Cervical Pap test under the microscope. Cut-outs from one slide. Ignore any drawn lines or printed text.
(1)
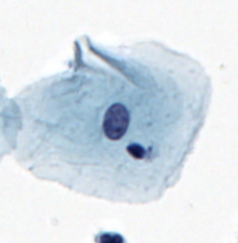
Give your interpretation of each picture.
Seen here: intermediate squamous cell(s) (category: normal cellular component).
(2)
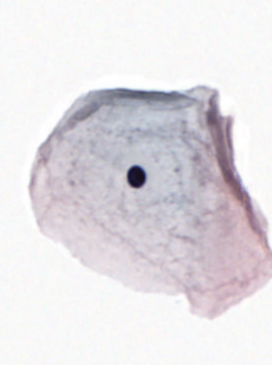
Interpretation: superficial squamous cell(s).